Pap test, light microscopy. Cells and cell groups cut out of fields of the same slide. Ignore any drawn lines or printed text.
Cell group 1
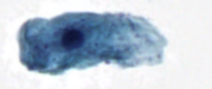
Superficial squamous cell(s).
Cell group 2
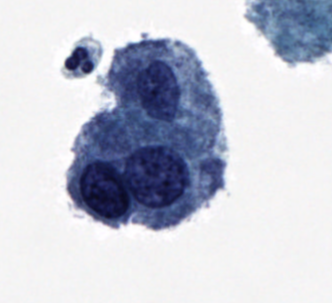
Read as atypical squamous cells, cannot exclude HSIL (ASC-H).
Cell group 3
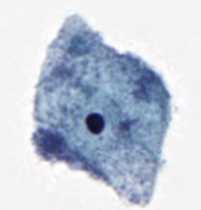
Superficial squamous cell(s). Category: normal cellular component.
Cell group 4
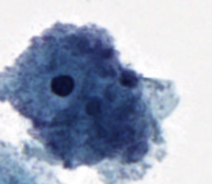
Gardnerella vaginalis (shift in flora suggestive of bacterial vaginosis). Category: organism.